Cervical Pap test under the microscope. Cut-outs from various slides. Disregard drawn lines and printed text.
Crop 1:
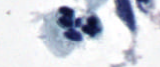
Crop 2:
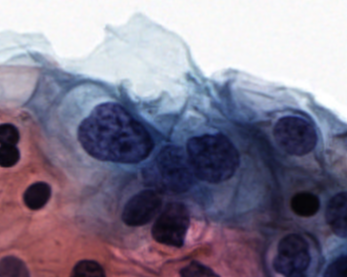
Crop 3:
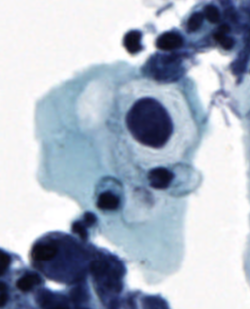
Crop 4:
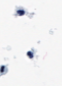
Crop 1: neutrophil(s)
Crop 2: low-grade squamous intraepithelial lesion (LSIL)
Crop 3: low-grade squamous intraepithelial lesion (LSIL)
Crop 4: neutrophil(s)